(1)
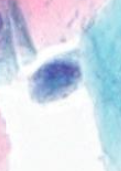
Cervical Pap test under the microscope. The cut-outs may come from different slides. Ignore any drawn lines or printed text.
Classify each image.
This shows Trichomonas vaginalis.
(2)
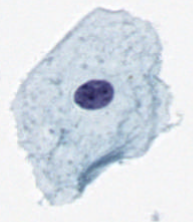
Seen here: intermediate squamous cell(s) (category: normal cellular component).
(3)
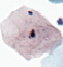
Read as superficial squamous cell(s).
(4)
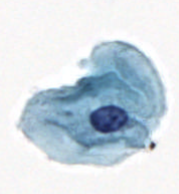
This shows intermediate squamous cell(s).
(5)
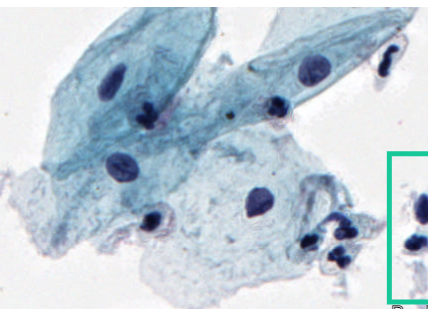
Seen here: intermediate squamous cell(s) (category: normal cellular component).
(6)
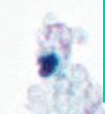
Interpretation: neutrophil(s).
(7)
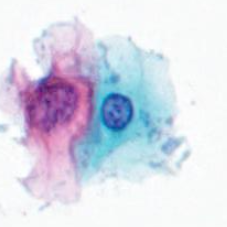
LSIL. Category: epithelial cell abnormality, squamous.
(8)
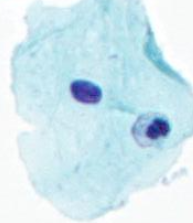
Seen here: superficial squamous cell(s) (category: normal cellular component).